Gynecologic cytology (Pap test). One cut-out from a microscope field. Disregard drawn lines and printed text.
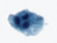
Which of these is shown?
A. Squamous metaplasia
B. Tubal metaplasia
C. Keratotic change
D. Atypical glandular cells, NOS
A. Squamous metaplasia